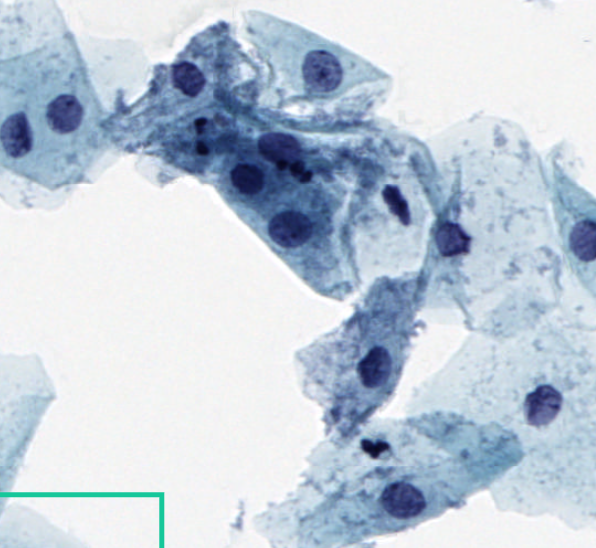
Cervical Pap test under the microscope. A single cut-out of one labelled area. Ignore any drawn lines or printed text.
{"finding": "Candida spp.", "category": "organism"}